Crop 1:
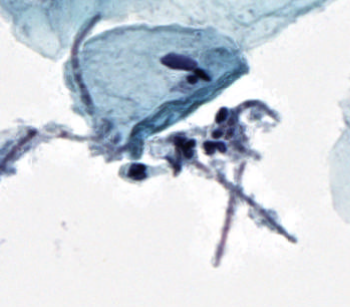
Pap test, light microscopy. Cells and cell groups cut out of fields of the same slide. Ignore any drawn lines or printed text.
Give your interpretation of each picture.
Interpretation: fungal organisms morphologically consistent with Candida spp.
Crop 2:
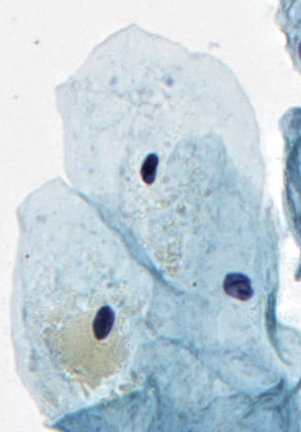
Seen here: superficial squamous cell(s) (category: normal cellular component).
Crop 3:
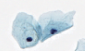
Seen here: superficial squamous cell(s) (category: normal cellular component).